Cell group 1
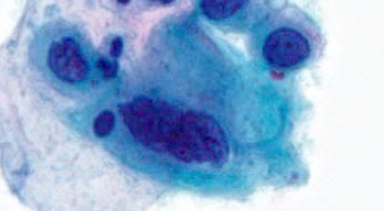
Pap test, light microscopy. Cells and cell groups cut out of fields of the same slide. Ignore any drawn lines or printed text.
Finding: HSIL
Category: epithelial cell abnormality, squamous
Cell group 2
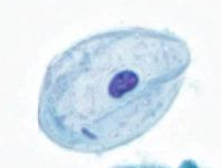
Finding: intermediate squamous cell(s)
Category: normal cellular component
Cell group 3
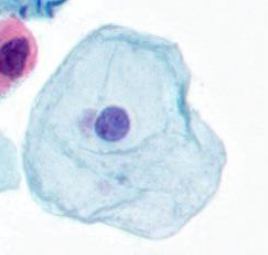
Finding: intermediate squamous cell(s)
Category: normal cellular component
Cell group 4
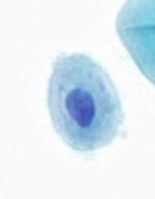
Finding: intermediate squamous cell(s)
Category: normal cellular component
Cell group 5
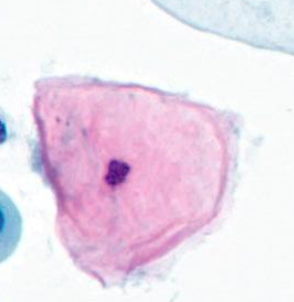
Finding: superficial squamous cell(s)
Category: normal cellular component